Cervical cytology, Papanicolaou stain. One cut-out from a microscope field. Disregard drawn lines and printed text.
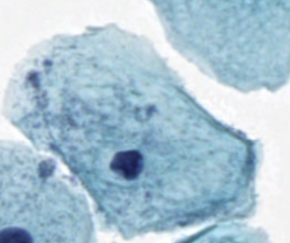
Finding: intermediate squamous cell(s)
Category: normal cellular component